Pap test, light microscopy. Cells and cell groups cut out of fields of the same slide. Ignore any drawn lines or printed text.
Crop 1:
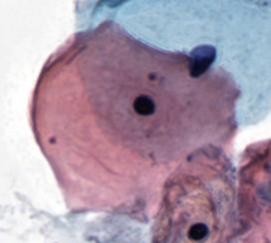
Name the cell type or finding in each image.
Superficial squamous cell(s). Category: normal cellular component.
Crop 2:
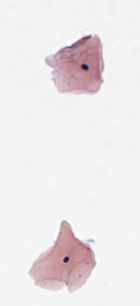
This shows superficial squamous cell(s).
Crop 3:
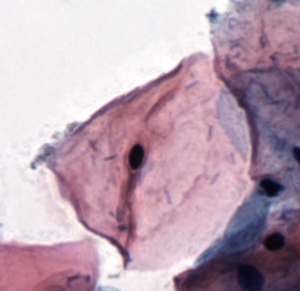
Superficial squamous cell(s).